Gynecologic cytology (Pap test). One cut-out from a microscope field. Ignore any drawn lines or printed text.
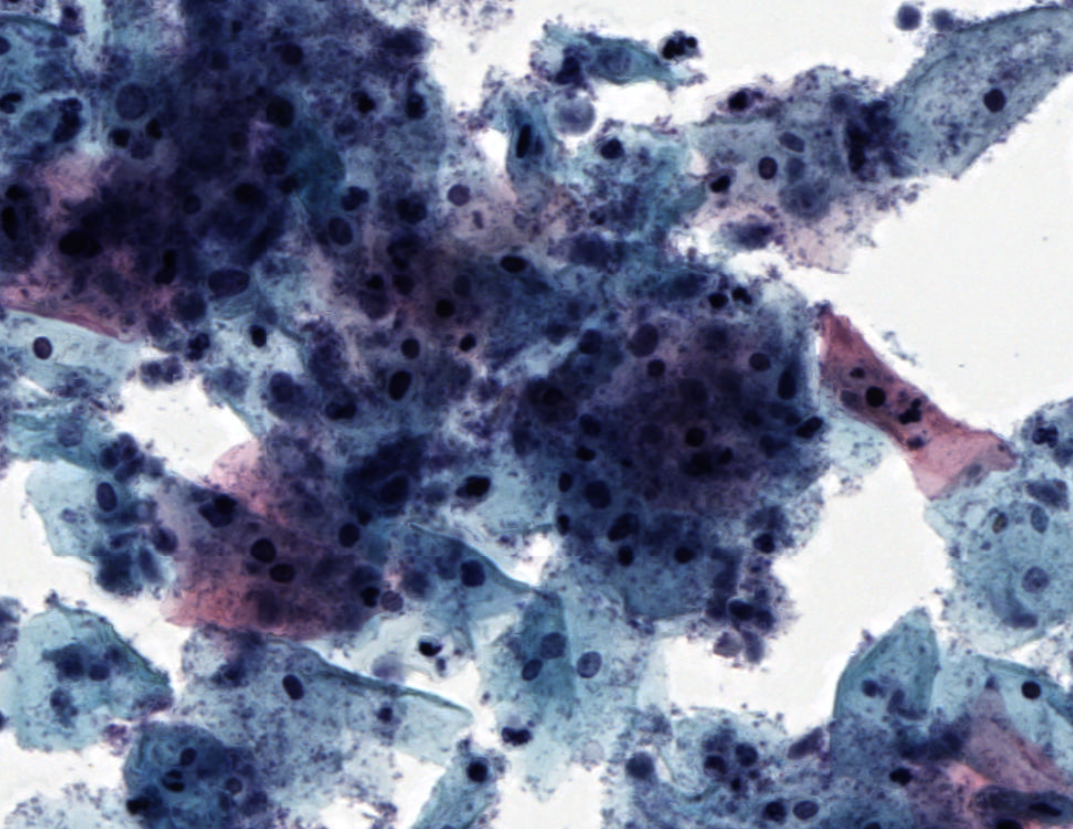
Finding: shift in flora suggestive of bacterial vaginosis
Category: organism